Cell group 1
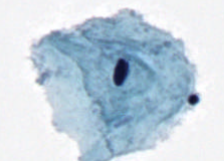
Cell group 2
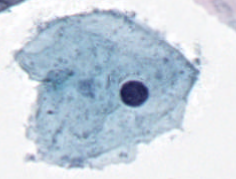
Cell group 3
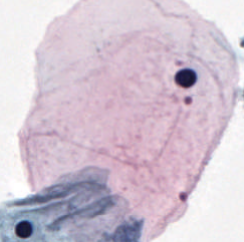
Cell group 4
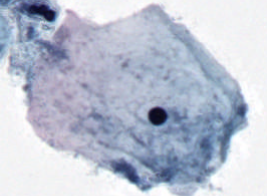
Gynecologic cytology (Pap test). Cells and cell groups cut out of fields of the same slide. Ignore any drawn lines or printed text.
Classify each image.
Cell group 1: superficial squamous cell(s)
Cell group 2: superficial squamous cell(s)
Cell group 3: superficial squamous cell(s)
Cell group 4: superficial squamous cell(s)